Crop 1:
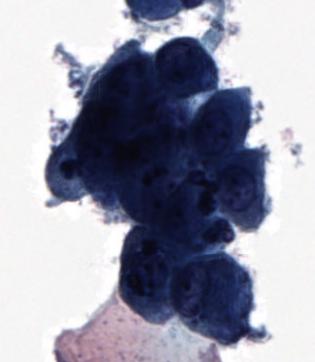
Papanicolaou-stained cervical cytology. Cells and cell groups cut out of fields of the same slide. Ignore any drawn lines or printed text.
The finding here is ASC-H.
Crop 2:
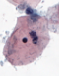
Read as superficial squamous cell(s).